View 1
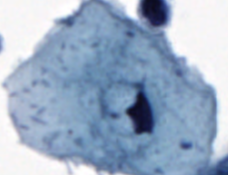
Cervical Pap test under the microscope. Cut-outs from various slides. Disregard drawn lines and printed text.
{"finding": "superficial squamous cell(s)", "category": "normal cellular component"}
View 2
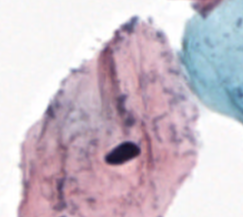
{"finding": "superficial squamous cell(s)", "category": "normal cellular component"}